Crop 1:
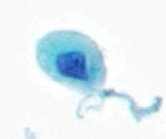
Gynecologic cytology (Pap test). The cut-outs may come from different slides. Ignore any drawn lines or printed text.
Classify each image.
This shows parabasal cell(s).
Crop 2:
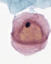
Seen here: superficial squamous cell(s) (category: normal cellular component).
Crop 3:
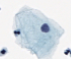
Seen here: intermediate squamous cell(s) (category: normal cellular component).
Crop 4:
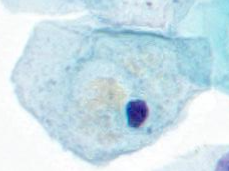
This shows intermediate squamous cell(s).
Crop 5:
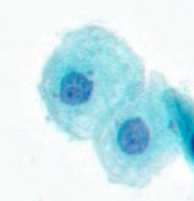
Read as parabasal cell(s).
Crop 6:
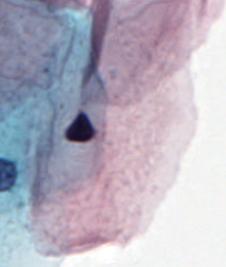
This shows superficial squamous cell(s).
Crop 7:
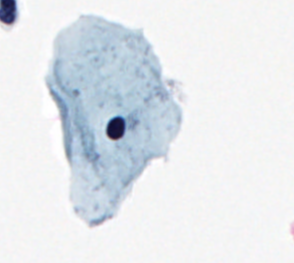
Seen here: superficial squamous cell(s) (category: normal cellular component).
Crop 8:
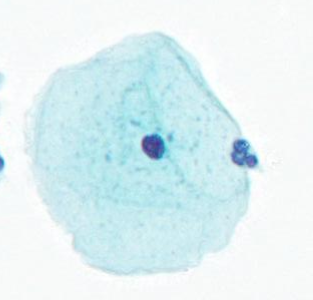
Intermediate squamous cell(s).